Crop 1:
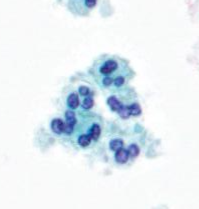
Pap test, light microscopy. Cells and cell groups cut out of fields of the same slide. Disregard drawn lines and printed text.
Finding: neutrophil(s)
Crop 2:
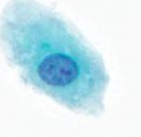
Finding: squamous metaplasia
Category: non-neoplastic finding
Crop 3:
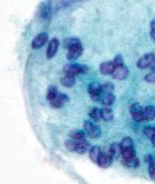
Finding: neutrophil(s)
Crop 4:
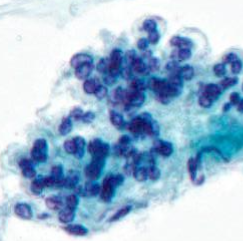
Finding: neutrophil(s)
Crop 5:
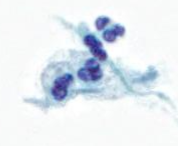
Finding: neutrophil(s)
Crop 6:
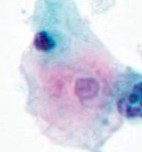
Finding: intermediate squamous cell(s)
Category: normal cellular component